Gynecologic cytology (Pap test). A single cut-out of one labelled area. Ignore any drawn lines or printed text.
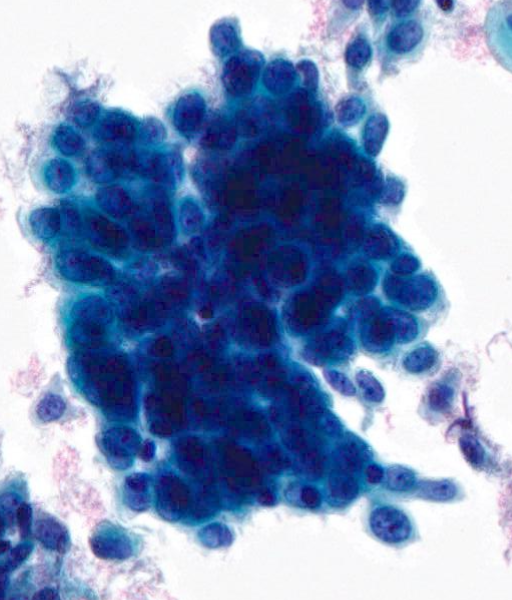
Finding: HSIL
Category: epithelial cell abnormality, squamous